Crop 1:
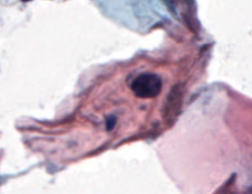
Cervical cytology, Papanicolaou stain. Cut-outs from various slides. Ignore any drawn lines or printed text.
Read as superficial squamous cell(s).
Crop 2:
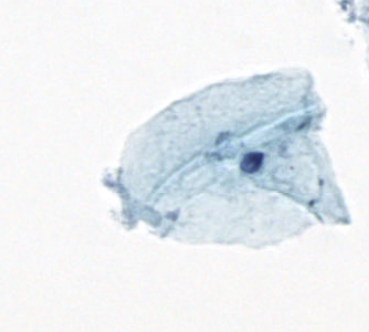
Read as superficial squamous cell(s).
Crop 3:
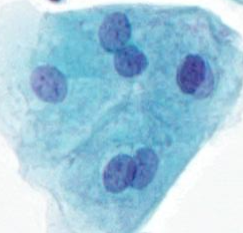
Intermediate squamous cell(s). Category: normal cellular component.
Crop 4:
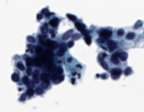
Atypical squamous cells, cannot exclude HSIL (ASC-H).
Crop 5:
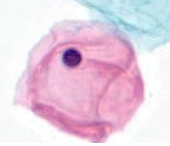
The finding here is superficial squamous cell(s).
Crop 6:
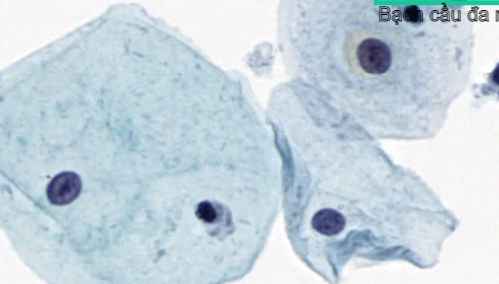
Read as intermediate squamous cell(s).